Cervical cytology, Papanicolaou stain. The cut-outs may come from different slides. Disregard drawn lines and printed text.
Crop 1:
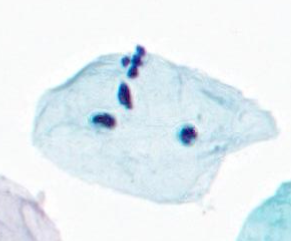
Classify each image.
Read as superficial squamous cell(s).
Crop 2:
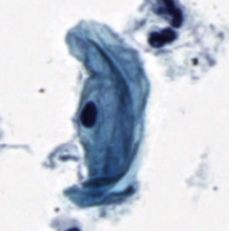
Seen here: superficial squamous cell(s) (category: normal cellular component).
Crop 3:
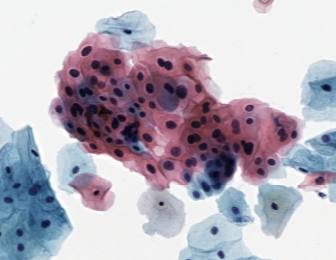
Interpretation: atypical squamous cells of undetermined significance (ASC-US).
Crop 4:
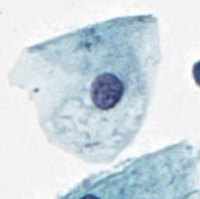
Seen here: intermediate squamous cell(s) (category: normal cellular component).
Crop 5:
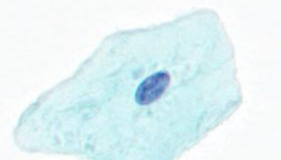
Intermediate squamous cell(s). Category: normal cellular component.
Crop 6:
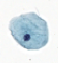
Read as intermediate squamous cell(s).
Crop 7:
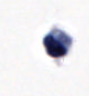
Interpretation: neutrophil(s).
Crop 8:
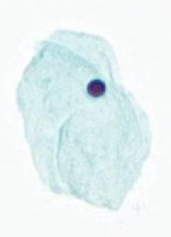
Interpretation: superficial squamous cell(s).